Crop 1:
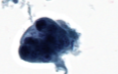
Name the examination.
Cervical Pap test under the microscope.
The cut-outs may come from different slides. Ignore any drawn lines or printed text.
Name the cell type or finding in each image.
Read as atypical glandular cells, favor neoplastic (AGC-FN).
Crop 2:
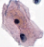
Seen here: superficial squamous cell(s) (category: normal cellular component).
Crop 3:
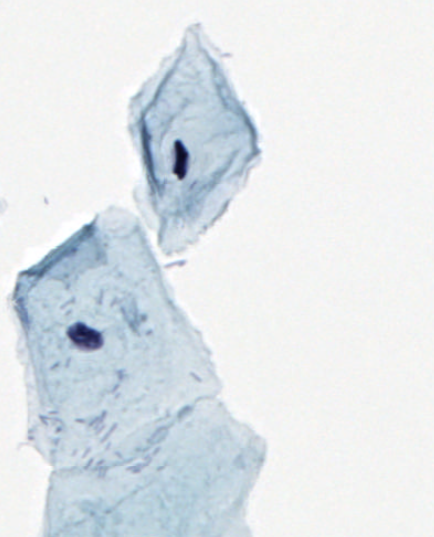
Interpretation: superficial squamous cell(s).
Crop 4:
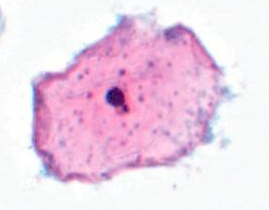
This shows superficial squamous cell(s).
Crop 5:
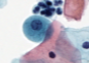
The finding here is squamous metaplasia.
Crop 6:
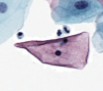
The finding here is superficial squamous cell(s).